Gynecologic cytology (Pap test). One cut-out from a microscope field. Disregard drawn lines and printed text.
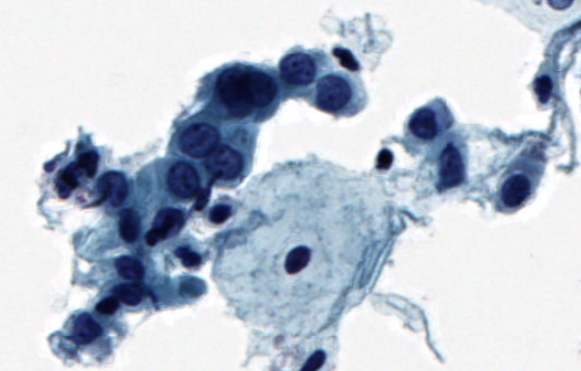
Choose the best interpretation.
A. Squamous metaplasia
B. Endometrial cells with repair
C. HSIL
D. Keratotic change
A. Squamous metaplasia